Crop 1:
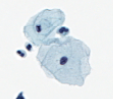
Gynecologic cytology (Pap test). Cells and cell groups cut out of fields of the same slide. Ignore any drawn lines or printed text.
Seen here: intermediate squamous cell(s) (category: normal cellular component).
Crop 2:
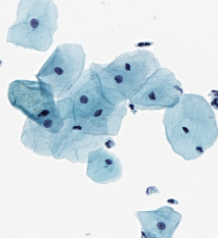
Read as intermediate squamous cell(s).
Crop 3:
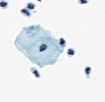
Intermediate squamous cell(s). Category: normal cellular component.
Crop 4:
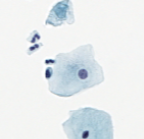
Intermediate squamous cell(s). Category: normal cellular component.
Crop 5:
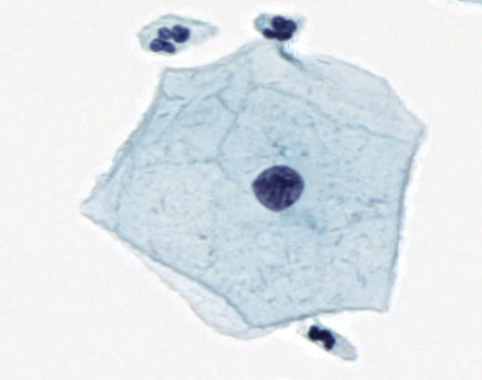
Intermediate squamous cell(s).
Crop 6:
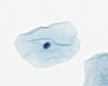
Intermediate squamous cell(s).
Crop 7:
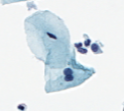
Intermediate squamous cell(s).
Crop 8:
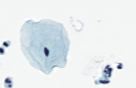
Interpretation: superficial squamous cell(s).